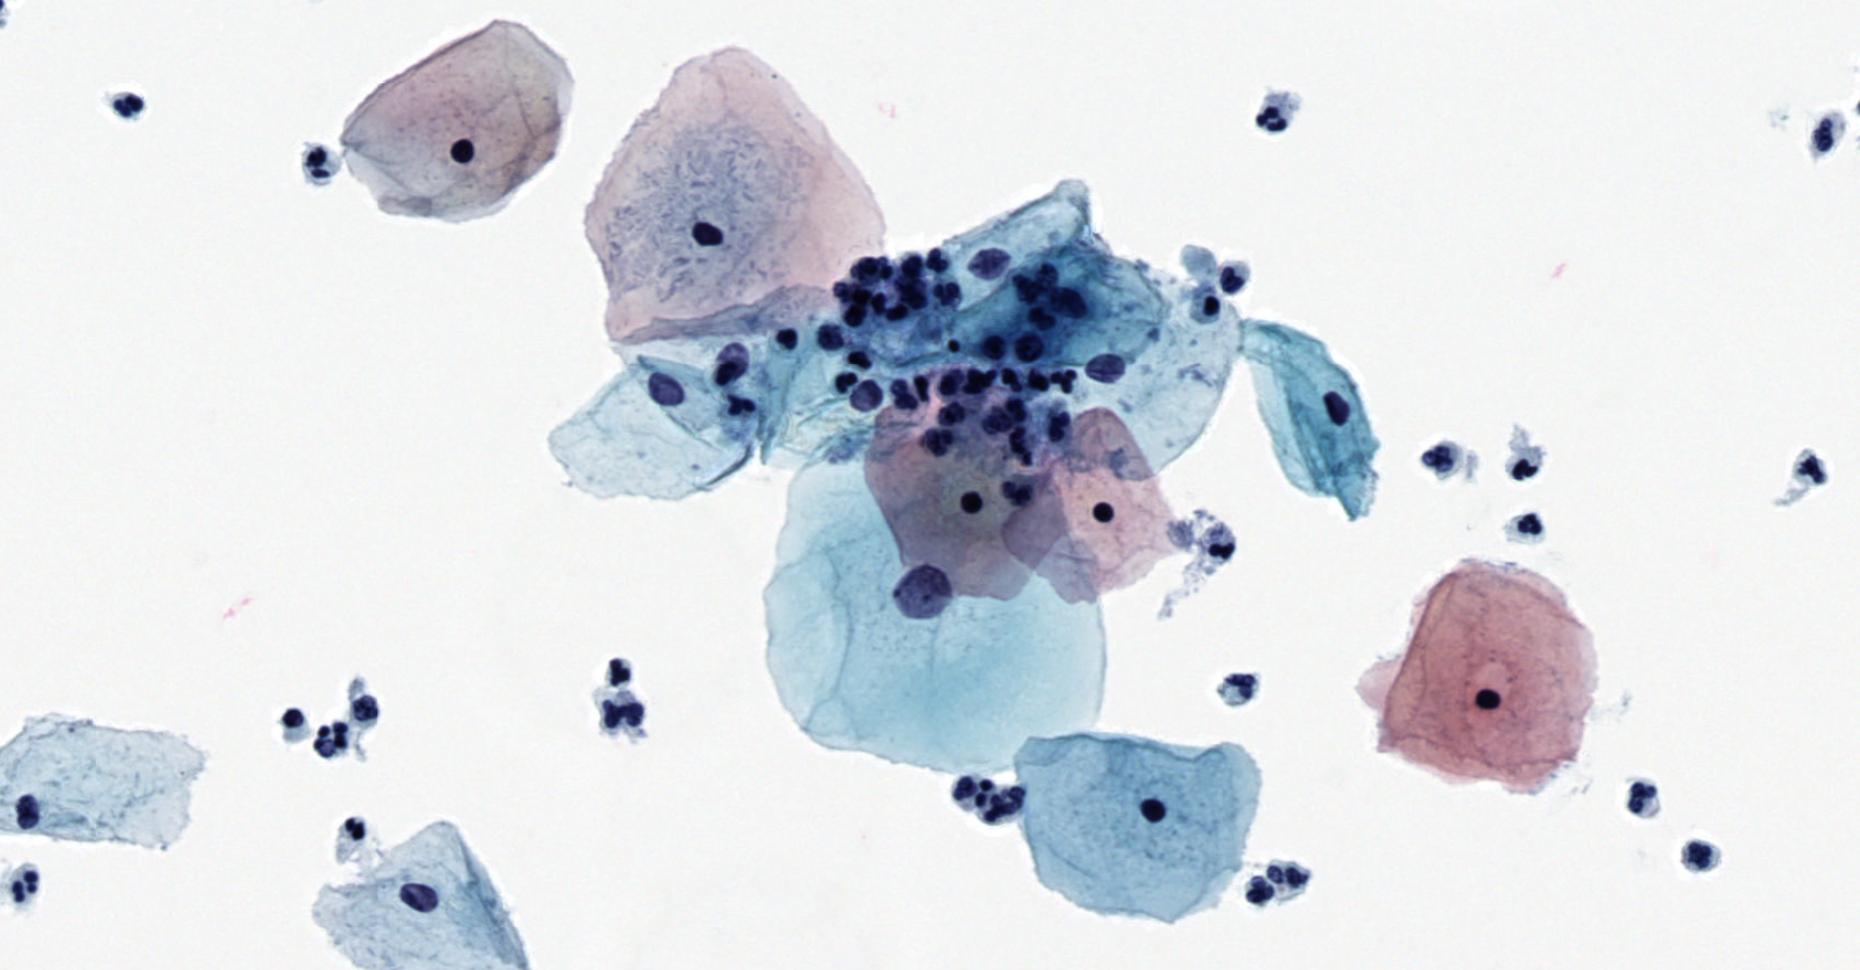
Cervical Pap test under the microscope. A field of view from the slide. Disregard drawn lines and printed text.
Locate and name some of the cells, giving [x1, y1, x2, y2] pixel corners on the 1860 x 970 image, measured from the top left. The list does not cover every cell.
- [232, 766, 612, 970]: intermediate squamous cell(s)
- [280, 18, 616, 241]: superficial squamous cell(s)
- [562, 0, 975, 355]: superficial squamous cell(s)
- [693, 418, 1254, 810]: intermediate squamous cell(s)
- [1346, 552, 1687, 864]: superficial squamous cell(s)